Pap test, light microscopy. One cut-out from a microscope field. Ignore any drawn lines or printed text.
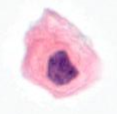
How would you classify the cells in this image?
Interpretation: ASC-US.